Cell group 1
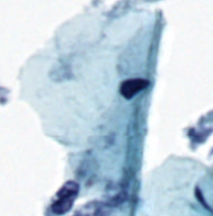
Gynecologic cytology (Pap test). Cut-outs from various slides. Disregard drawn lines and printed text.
The finding here is superficial squamous cell(s).
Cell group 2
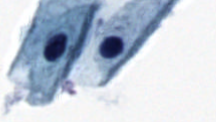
Intermediate squamous cell(s). Category: normal cellular component.
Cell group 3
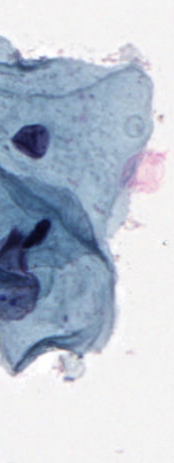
Intermediate squamous cell(s). Category: normal cellular component.
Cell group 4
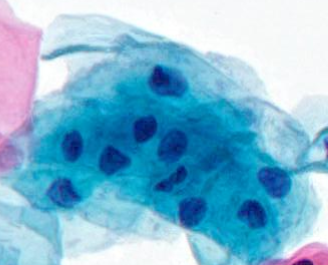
Read as intermediate squamous cell(s).
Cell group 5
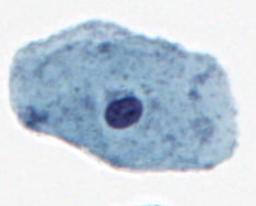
The finding here is intermediate squamous cell(s).
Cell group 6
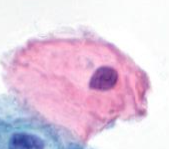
Read as keratotic change.